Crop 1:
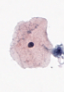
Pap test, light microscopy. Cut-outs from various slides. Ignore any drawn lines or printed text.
Finding: superficial squamous cell(s)
Category: normal cellular component
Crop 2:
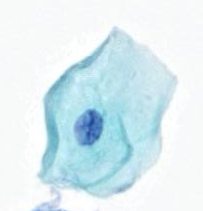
Finding: intermediate squamous cell(s)
Category: normal cellular component
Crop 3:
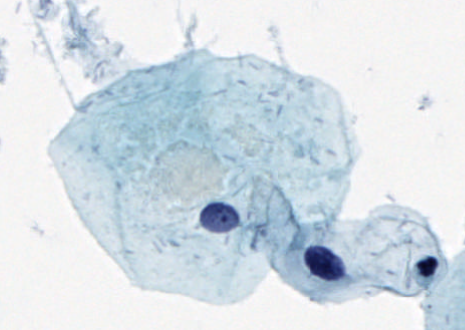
Finding: superficial squamous cell(s)
Category: normal cellular component